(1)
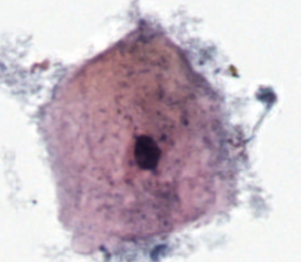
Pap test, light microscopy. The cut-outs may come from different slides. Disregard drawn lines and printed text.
The finding here is superficial squamous cell(s).
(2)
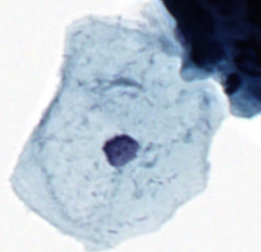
This shows intermediate squamous cell(s).
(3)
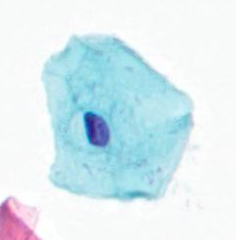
Read as intermediate squamous cell(s).
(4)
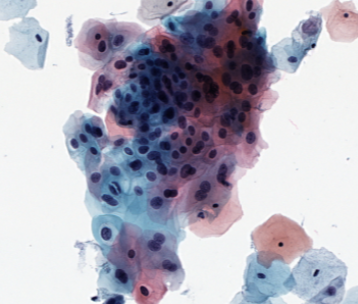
The finding here is ASC-US.
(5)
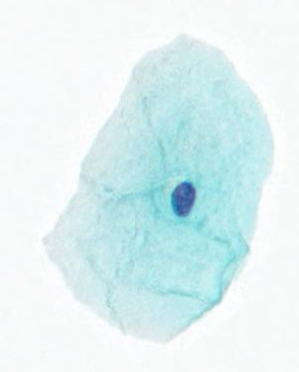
This shows intermediate squamous cell(s).
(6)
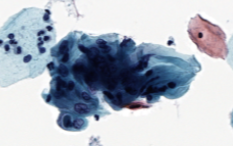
Read as endocervical glandular cell(s).
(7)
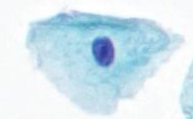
Interpretation: intermediate squamous cell(s).
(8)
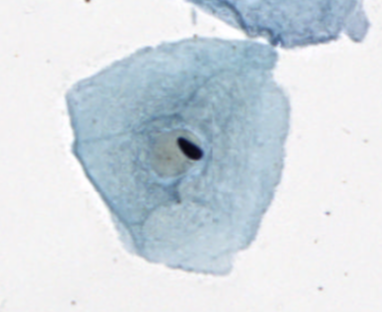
Read as superficial squamous cell(s).